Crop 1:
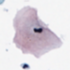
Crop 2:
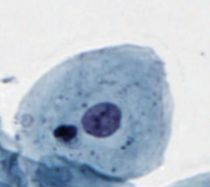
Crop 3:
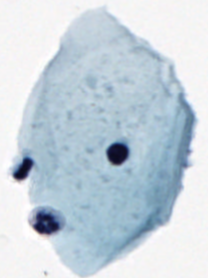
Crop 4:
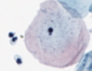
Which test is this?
Papanicolaou-stained cervical cytology.
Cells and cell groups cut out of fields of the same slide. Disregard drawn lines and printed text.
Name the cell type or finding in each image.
Crop 1: superficial squamous cell(s)
Crop 2: intermediate squamous cell(s)
Crop 3: superficial squamous cell(s)
Crop 4: superficial squamous cell(s)